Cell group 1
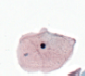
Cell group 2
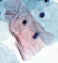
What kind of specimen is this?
Papanicolaou-stained cervical cytology.
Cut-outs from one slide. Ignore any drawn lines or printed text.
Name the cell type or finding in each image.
Cell group 1: superficial squamous cell(s)
Cell group 2: superficial squamous cell(s)